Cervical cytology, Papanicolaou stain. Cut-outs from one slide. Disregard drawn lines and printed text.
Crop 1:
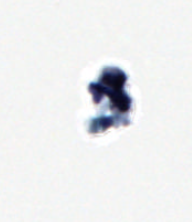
{"finding": "neutrophil(s)"}
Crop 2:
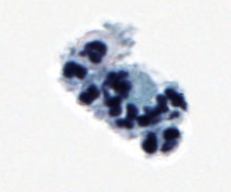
{"finding": "neutrophil(s)"}
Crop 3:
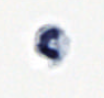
{"finding": "neutrophil(s)"}
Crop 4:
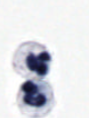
{"finding": "neutrophil(s)"}
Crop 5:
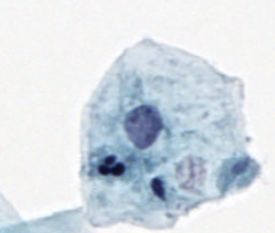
{"finding": "intermediate squamous cell(s)", "category": "normal cellular component"}